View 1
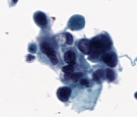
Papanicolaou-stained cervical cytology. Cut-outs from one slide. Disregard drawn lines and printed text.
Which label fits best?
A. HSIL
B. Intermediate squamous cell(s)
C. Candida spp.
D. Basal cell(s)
A. HSIL
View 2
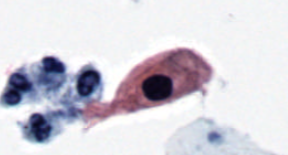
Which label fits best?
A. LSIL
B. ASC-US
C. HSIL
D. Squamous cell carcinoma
B. ASC-US